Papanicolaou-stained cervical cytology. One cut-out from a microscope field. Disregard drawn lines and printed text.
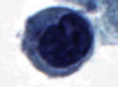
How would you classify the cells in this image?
ASC-H. Category: epithelial cell abnormality, squamous.